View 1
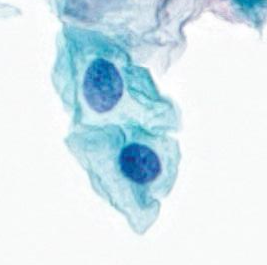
Gynecologic cytology (Pap test).
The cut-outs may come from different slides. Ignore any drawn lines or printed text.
Finding: low-grade squamous intraepithelial lesion (LSIL)
Category: epithelial cell abnormality, squamous
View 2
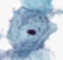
Finding: Gardnerella vaginalis
Category: organism
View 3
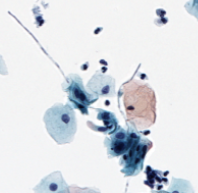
Finding: fungal organisms morphologically consistent with Candida spp.
Category: organism